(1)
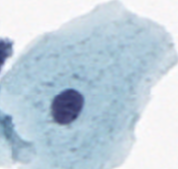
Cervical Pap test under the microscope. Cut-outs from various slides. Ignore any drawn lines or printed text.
This shows intermediate squamous cell(s).
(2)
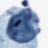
Gardnerella vaginalis (shift in flora suggestive of bacterial vaginosis). Category: organism.